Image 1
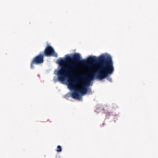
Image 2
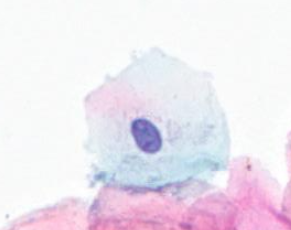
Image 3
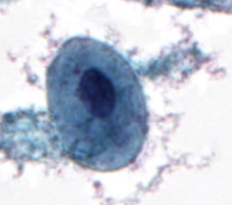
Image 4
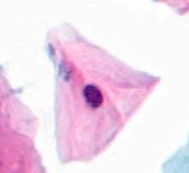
Gynecologic cytology (Pap test).
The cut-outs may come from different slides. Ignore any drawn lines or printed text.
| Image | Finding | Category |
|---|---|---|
| 1 | ASC-H | epithelial cell abnormality, squamous |
| 2 | intermediate squamous cell(s) | normal cellular component |
| 3 | parabasal cell(s) | normal cellular component |
| 4 | superficial squamous cell(s) | normal cellular component |